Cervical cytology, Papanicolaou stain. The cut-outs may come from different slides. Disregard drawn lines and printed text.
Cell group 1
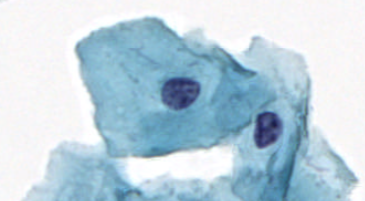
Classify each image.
Read as intermediate squamous cell(s).
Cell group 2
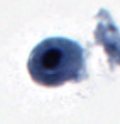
This shows basal cell(s).
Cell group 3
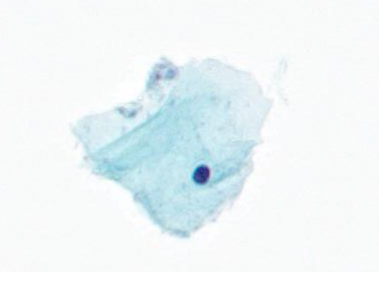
This shows superficial squamous cell(s).
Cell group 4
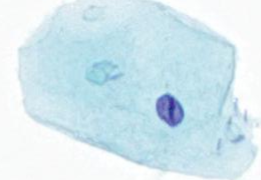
The finding here is intermediate squamous cell(s).